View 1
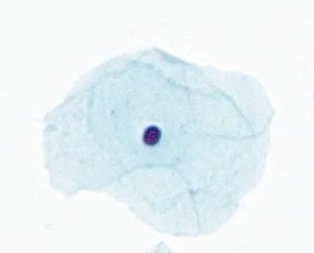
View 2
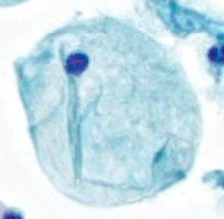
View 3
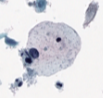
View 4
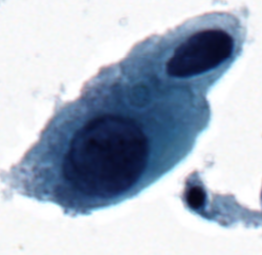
Papanicolaou-stained cervical cytology.
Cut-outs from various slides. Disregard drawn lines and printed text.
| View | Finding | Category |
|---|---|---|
| 1 | superficial squamous cell(s) | normal cellular component |
| 2 | superficial squamous cell(s) | normal cellular component |
| 3 | superficial squamous cell(s) | normal cellular component |
| 4 | high-grade squamous intraepithelial lesion (HSIL) | epithelial cell abnormality, squamous |